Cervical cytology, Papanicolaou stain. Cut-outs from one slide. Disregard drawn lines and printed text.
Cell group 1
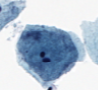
Finding: Gardnerella vaginalis
Category: organism
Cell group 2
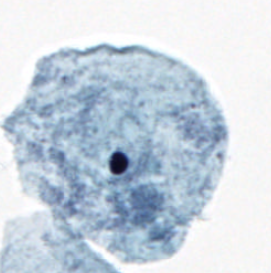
Finding: Gardnerella vaginalis
Category: organism
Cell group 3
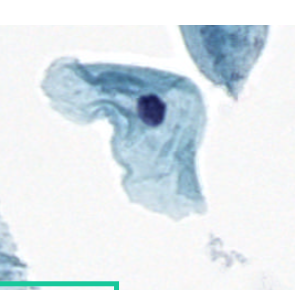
Finding: intermediate squamous cell(s)
Category: normal cellular component